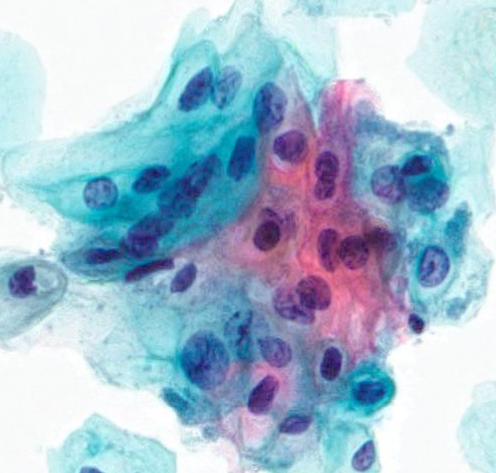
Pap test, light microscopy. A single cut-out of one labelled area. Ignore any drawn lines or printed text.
Finding: low-grade squamous intraepithelial lesion (LSIL)
Category: epithelial cell abnormality, squamous